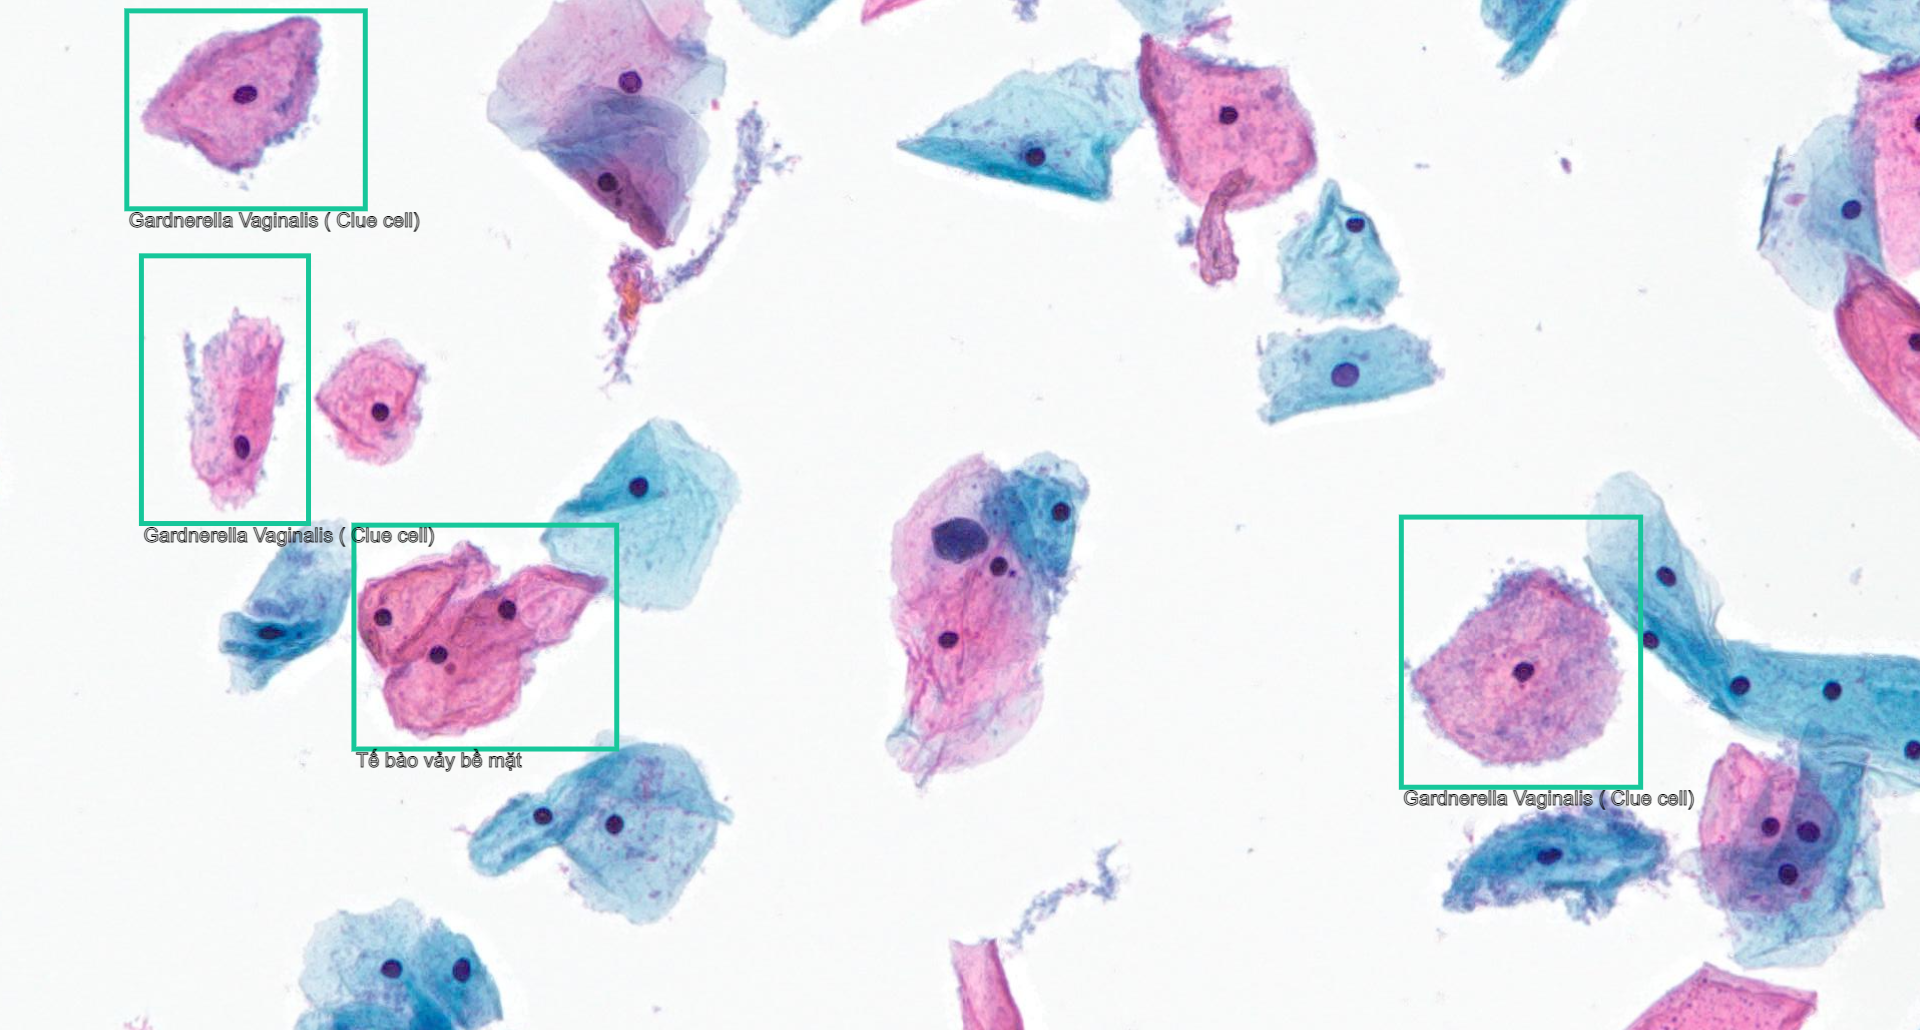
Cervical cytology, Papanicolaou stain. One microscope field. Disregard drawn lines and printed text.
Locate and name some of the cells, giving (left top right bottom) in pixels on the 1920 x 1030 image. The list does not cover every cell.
1. Superficial squamous cell(s): (127 11 365 209)
2. Gardnerella vaginalis: (141 256 309 524)
3. Superficial squamous cell(s): (354 525 617 749)
4. Intermediate squamous cell(s): (1236 319 1480 436)
5. Gardnerella vaginalis: (1401 517 1641 787)